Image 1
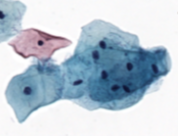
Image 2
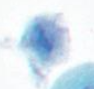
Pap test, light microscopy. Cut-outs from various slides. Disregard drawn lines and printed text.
Image 1: intermediate squamous cell(s)
Image 2: Trichomonas vaginalis